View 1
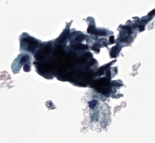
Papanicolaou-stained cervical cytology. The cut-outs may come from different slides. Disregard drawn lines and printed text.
The finding here is high-grade squamous intraepithelial lesion (HSIL).
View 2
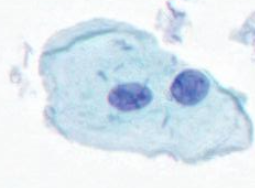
Intermediate squamous cell(s). Category: normal cellular component.
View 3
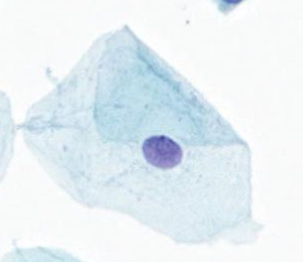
This shows intermediate squamous cell(s).
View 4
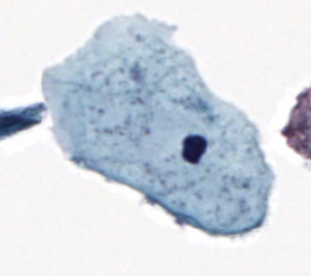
Intermediate squamous cell(s). Category: normal cellular component.
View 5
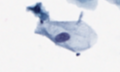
Seen here: intermediate squamous cell(s) (category: normal cellular component).